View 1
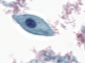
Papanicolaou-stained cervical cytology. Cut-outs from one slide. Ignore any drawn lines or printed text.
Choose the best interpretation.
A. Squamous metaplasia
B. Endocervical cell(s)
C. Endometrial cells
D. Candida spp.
A. Squamous metaplasia
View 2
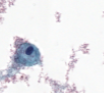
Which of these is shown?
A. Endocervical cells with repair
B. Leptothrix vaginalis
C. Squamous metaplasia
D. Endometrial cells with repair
C. Squamous metaplasia
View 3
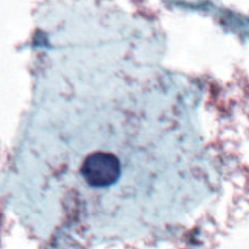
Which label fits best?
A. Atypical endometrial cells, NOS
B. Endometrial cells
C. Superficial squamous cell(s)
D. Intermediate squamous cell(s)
D. Intermediate squamous cell(s)